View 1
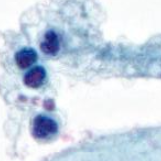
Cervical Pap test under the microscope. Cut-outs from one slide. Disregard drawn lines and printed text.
This shows neutrophil(s).
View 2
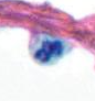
Neutrophil(s).
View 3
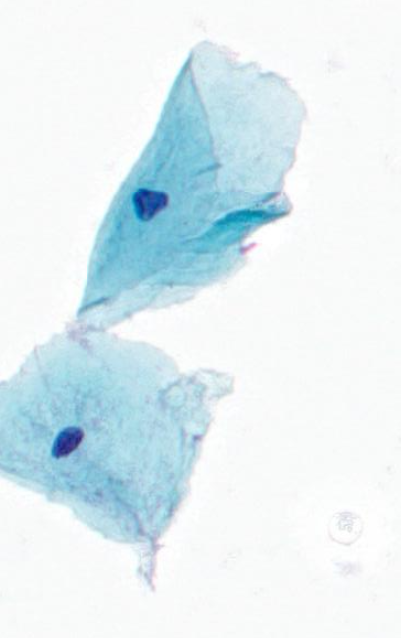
Superficial squamous cell(s). Category: normal cellular component.
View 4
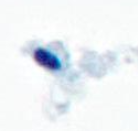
The finding here is neutrophil(s).
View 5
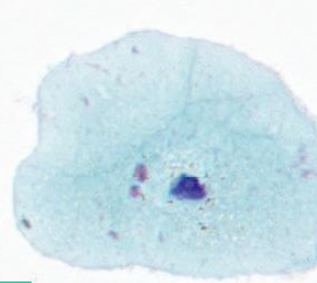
Superficial squamous cell(s). Category: normal cellular component.